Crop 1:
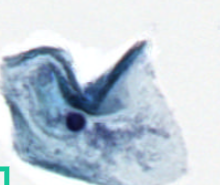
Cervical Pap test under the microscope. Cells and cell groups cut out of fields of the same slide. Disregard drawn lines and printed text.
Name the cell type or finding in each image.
Seen here: superficial squamous cell(s) (category: normal cellular component).
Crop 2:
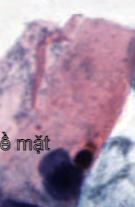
Seen here: superficial squamous cell(s) (category: normal cellular component).